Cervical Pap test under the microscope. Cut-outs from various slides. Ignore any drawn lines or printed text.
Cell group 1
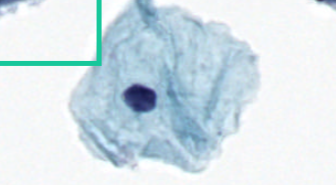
{"finding": "intermediate squamous cell(s)", "category": "normal cellular component"}
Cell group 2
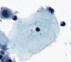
{"finding": "superficial squamous cell(s)", "category": "normal cellular component"}
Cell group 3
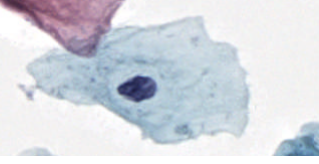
{"finding": "intermediate squamous cell(s)", "category": "normal cellular component"}
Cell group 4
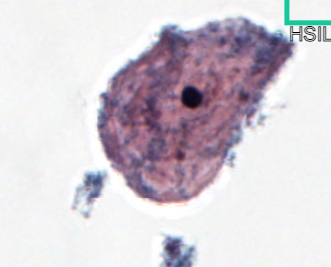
{"finding": "superficial squamous cell(s)", "category": "normal cellular component"}
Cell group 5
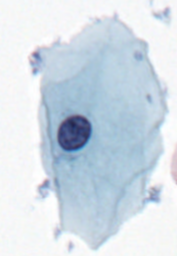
{"finding": "intermediate squamous cell(s)", "category": "normal cellular component"}
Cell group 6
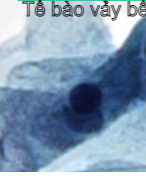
{"finding": "intermediate squamous cell(s)", "category": "normal cellular component"}